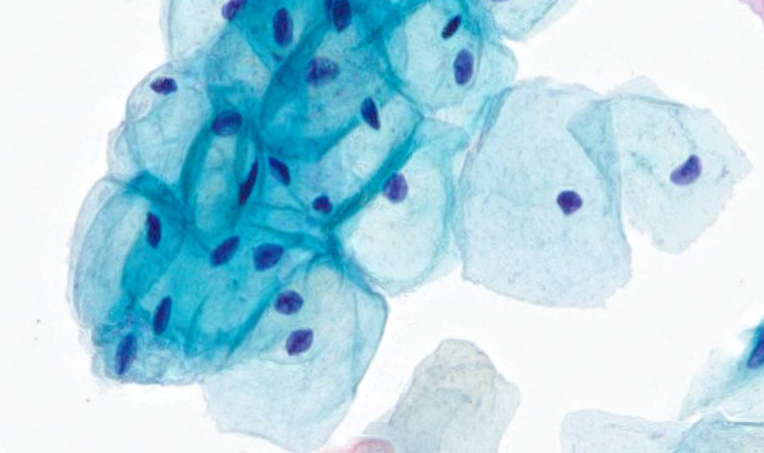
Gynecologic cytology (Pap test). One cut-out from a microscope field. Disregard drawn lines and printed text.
Intermediate squamous cell(s).